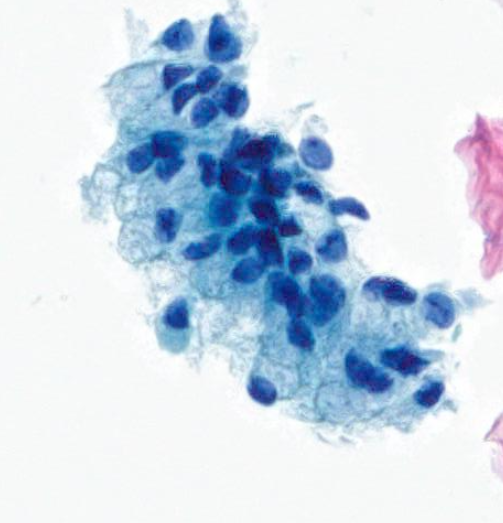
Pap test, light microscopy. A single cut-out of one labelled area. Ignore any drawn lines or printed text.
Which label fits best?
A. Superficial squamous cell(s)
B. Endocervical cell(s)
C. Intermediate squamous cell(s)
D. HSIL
B. Endocervical cell(s)